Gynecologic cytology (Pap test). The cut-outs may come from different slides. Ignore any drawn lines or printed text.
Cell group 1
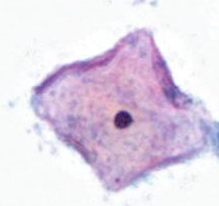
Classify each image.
Interpretation: superficial squamous cell(s).
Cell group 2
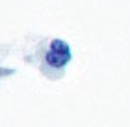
Read as neutrophil(s).
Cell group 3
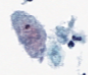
Seen here: Gardnerella vaginalis (shift in flora suggestive of bacterial vaginosis) (category: organism).
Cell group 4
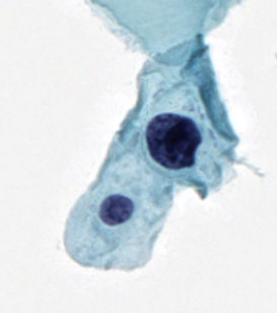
Low-grade squamous intraepithelial lesion (LSIL).